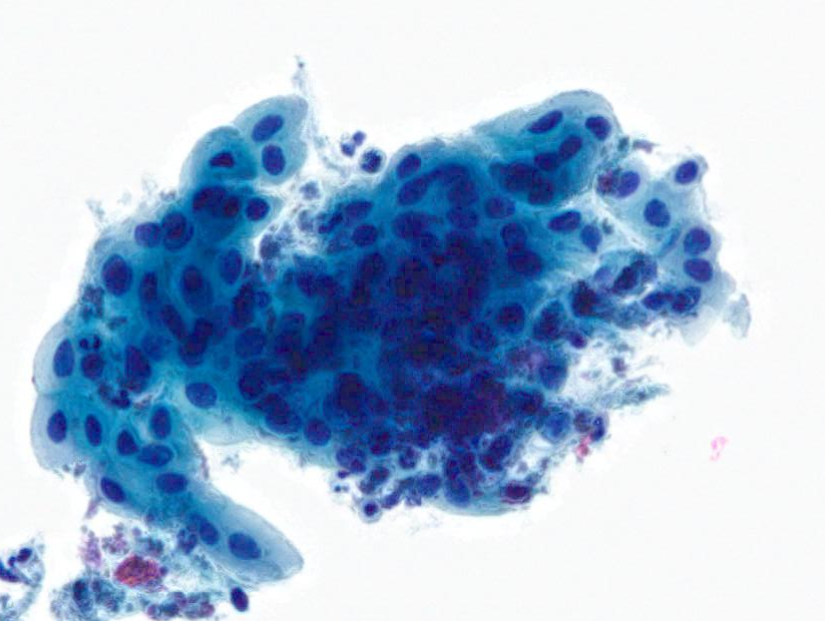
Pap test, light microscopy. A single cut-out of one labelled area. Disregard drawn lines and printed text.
Interpretation: squamous metaplasia.